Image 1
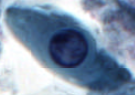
Pap test, light microscopy.
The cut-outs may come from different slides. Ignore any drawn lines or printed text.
{"finding": "squamous metaplasia", "category": "non-neoplastic finding"}
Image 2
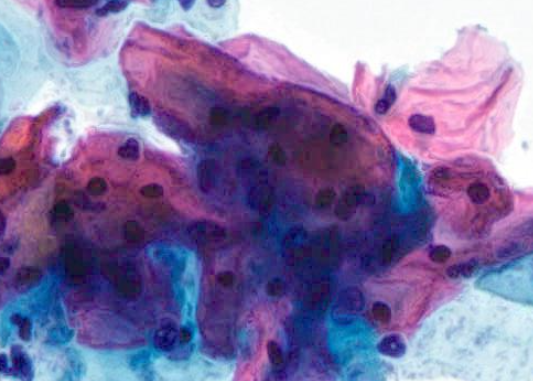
{"finding": "keratotic change", "category": "non-neoplastic finding"}
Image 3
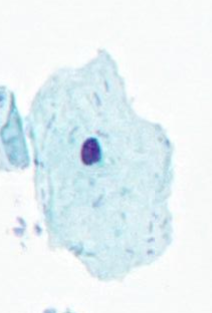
{"finding": "superficial squamous cell(s)", "category": "normal cellular component"}
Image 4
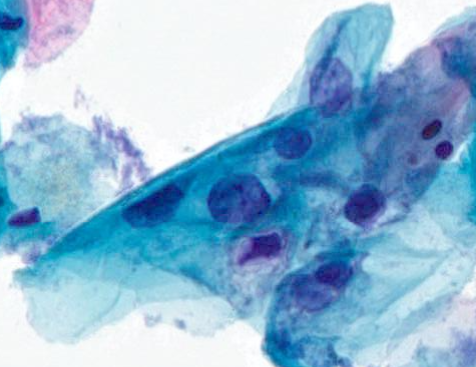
{"finding": "ASC-US", "category": "epithelial cell abnormality, squamous"}
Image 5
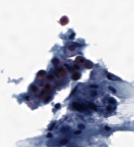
{"finding": "parabasal cell(s)", "category": "normal cellular component"}
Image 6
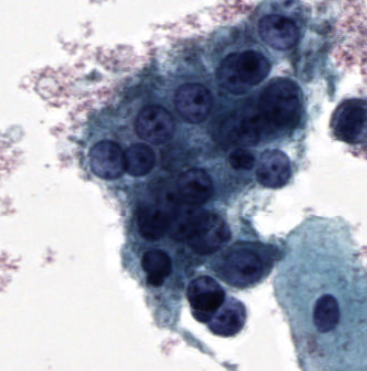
{"finding": "adenocarcinoma, NOS", "category": "epithelial cell abnormality, glandular"}
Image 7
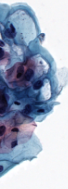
{"finding": "LSIL", "category": "epithelial cell abnormality, squamous"}
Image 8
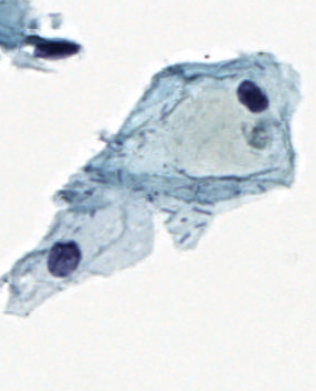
{"finding": "intermediate squamous cell(s)", "category": "normal cellular component"}